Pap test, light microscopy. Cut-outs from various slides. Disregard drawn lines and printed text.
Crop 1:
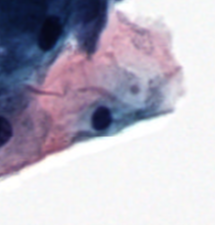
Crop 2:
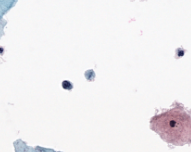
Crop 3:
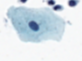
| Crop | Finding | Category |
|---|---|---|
| 1 | superficial squamous cell(s) | normal cellular component |
| 2 | Trichomonas vaginalis | organism |
| 3 | intermediate squamous cell(s) | normal cellular component |